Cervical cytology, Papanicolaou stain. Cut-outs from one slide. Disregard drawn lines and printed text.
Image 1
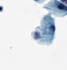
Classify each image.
Trichomonas vaginalis.
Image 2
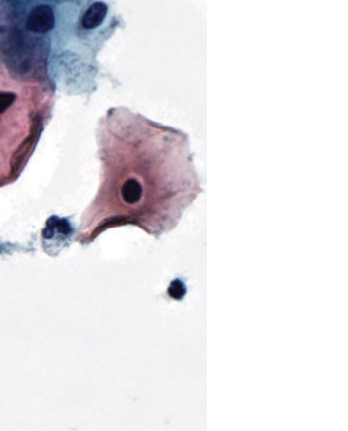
This shows squamous cell(s) with a perinuclear halo.
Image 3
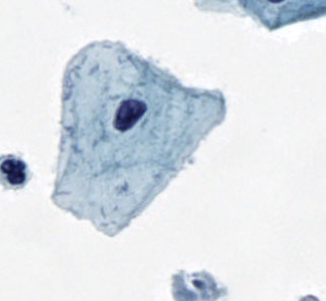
Intermediate squamous cell(s). Category: normal cellular component.
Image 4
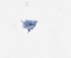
Seen here: Trichomonas vaginalis (category: organism).